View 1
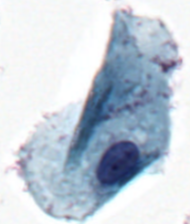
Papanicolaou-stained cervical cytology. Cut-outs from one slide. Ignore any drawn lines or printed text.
Seen here: squamous cell(s) with repair (category: non-neoplastic finding).
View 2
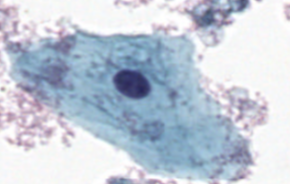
Squamous cell(s) with repair. Category: non-neoplastic finding.
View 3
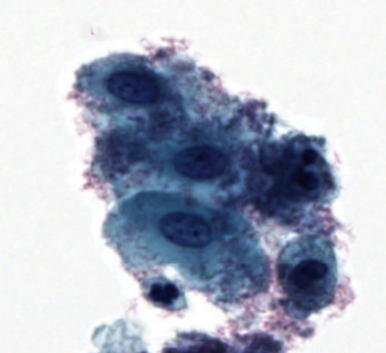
This shows parabasal cell(s).
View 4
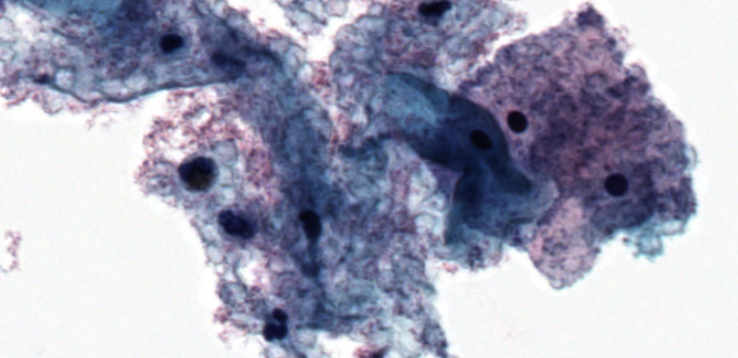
Shift in flora suggestive of bacterial vaginosis.
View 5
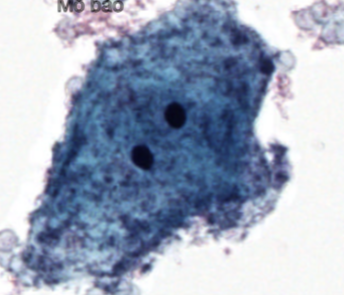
This shows shift in flora suggestive of bacterial vaginosis.